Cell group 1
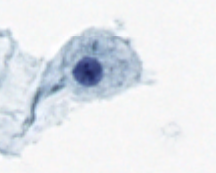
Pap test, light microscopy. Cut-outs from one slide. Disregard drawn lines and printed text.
Parabasal cell(s).
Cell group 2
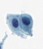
Seen here: parabasal cell(s) (category: normal cellular component).
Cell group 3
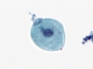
The finding here is parabasal cell(s).
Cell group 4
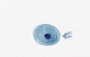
Read as parabasal cell(s).
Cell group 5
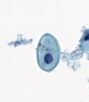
The finding here is parabasal cell(s).